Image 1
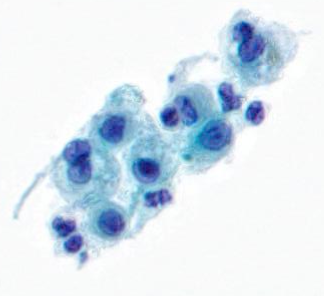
Pap test, light microscopy.
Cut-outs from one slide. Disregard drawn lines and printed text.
Finding: histiocyte(s)
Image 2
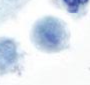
Finding: Trichomonas vaginalis
Category: organism
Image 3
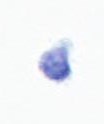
Finding: Trichomonas vaginalis
Category: organism